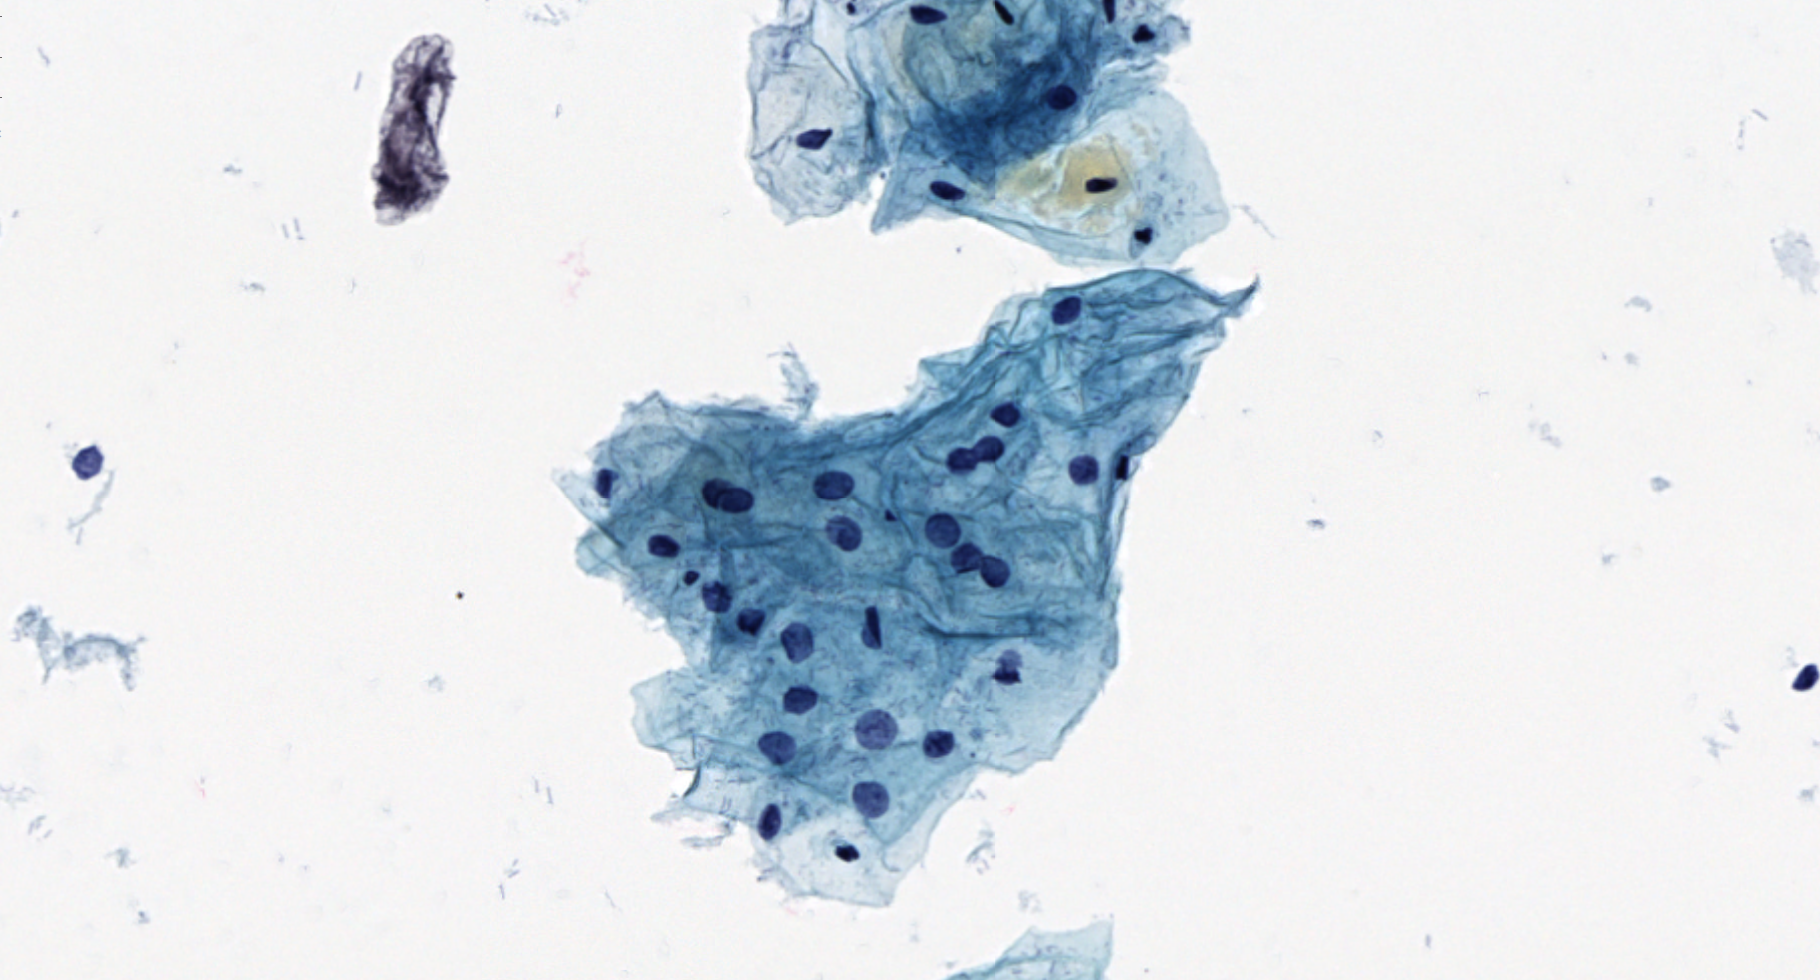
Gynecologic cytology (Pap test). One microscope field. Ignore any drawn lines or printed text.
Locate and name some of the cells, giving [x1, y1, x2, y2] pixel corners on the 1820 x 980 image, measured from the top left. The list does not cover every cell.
Squamous cell(s) with repair at [559, 248, 1334, 931]
Intermediate squamous cell(s) at [712, 2, 886, 245]